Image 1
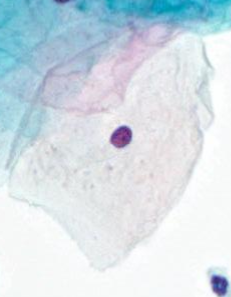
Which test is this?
Gynecologic cytology (Pap test).
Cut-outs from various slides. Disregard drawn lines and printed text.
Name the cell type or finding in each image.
Read as superficial squamous cell(s).
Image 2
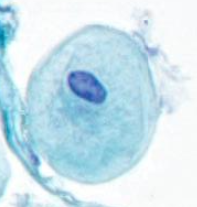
This shows intermediate squamous cell(s).
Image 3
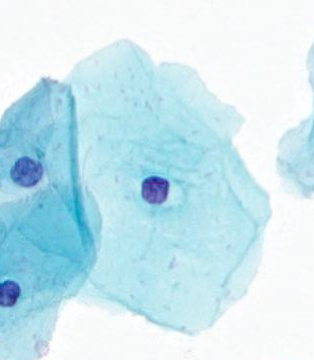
Intermediate squamous cell(s). Category: normal cellular component.
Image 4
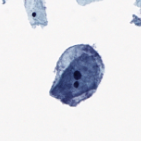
Gardnerella vaginalis. Category: organism.
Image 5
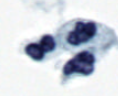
The finding here is neutrophil(s).
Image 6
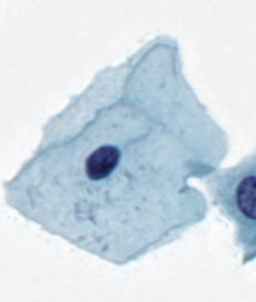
Intermediate squamous cell(s).
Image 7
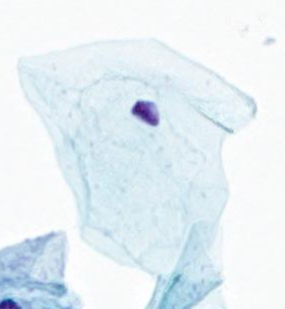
ASC-US.
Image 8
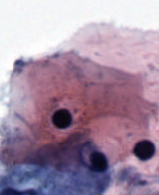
Seen here: superficial squamous cell(s) (category: normal cellular component).